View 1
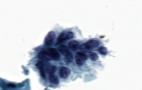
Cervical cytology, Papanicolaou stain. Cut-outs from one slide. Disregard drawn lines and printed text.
{"finding": "atypical glandular cells, favor neoplastic", "category": "epithelial cell abnormality, glandular"}
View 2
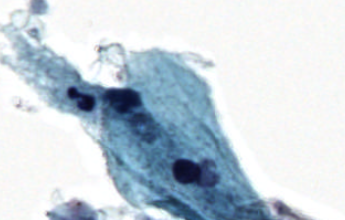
{"finding": "intermediate squamous cell(s)", "category": "normal cellular component"}
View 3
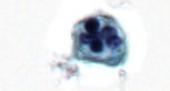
{"finding": "atypical glandular cells, favor neoplastic", "category": "epithelial cell abnormality, glandular"}